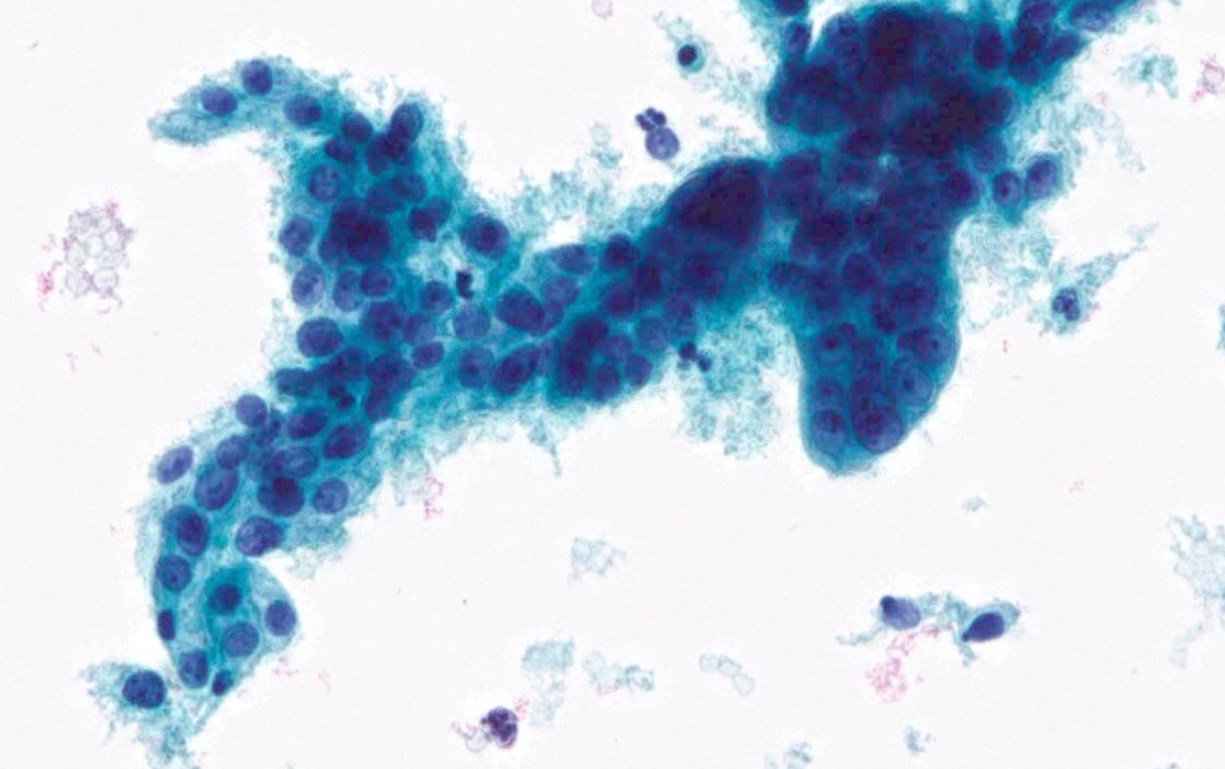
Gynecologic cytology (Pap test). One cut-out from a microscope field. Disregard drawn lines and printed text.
{"finding": "endocervical cell(s)", "category": "normal cellular component"}